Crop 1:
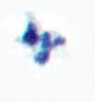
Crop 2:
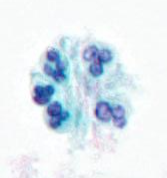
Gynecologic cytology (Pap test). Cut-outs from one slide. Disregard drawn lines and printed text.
Crop 1: polymorphonuclear neutrophil(s)
Crop 2: polymorphonuclear neutrophil(s)